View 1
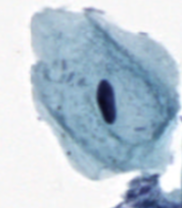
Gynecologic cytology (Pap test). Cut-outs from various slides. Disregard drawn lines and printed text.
Seen here: superficial squamous cell(s) (category: normal cellular component).
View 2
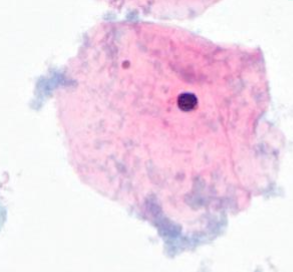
Read as superficial squamous cell(s).
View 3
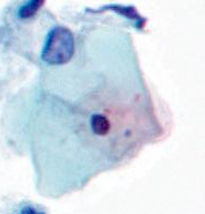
Superficial squamous cell(s).
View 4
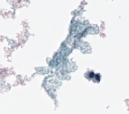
Candida spp. Category: organism.